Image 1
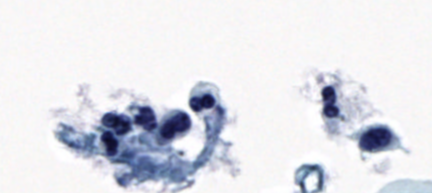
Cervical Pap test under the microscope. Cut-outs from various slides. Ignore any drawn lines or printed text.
{"finding": "neutrophil(s)"}
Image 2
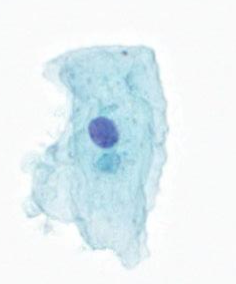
{"finding": "intermediate squamous cell(s)", "category": "normal cellular component"}
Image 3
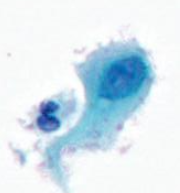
{"finding": "squamous metaplasia", "category": "non-neoplastic finding"}